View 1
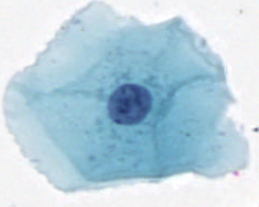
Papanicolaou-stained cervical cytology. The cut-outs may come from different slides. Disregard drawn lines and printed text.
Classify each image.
Intermediate squamous cell(s).
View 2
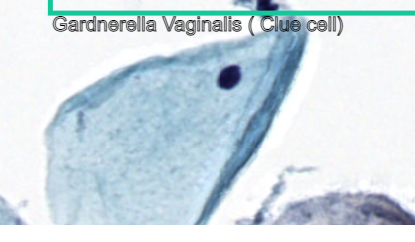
Seen here: superficial squamous cell(s) (category: normal cellular component).
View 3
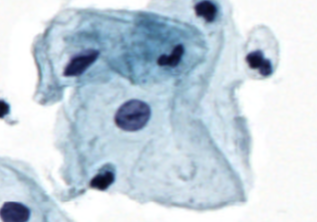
Seen here: intermediate squamous cell(s) (category: normal cellular component).
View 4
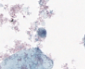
Interpretation: Trichomonas vaginalis.